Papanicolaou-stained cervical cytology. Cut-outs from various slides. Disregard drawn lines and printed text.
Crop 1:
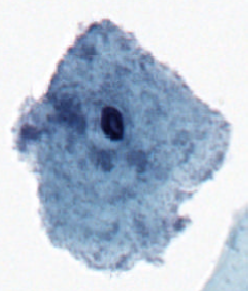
Seen here: shift in flora suggestive of bacterial vaginosis (category: organism).
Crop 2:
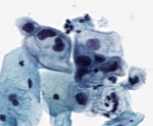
LSIL.
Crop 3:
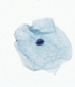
The finding here is intermediate squamous cell(s).
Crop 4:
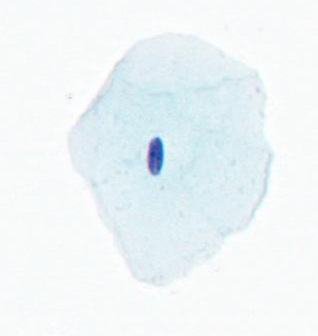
This shows superficial squamous cell(s).